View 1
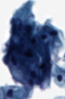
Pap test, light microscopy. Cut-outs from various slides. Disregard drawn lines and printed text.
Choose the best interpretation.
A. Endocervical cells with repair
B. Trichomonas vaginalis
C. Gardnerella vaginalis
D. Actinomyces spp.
C. Gardnerella vaginalis
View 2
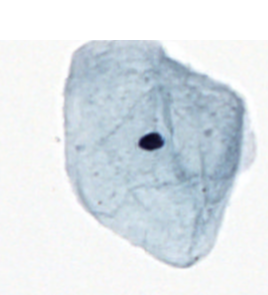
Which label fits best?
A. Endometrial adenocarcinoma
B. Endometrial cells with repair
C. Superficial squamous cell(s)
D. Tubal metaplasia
C. Superficial squamous cell(s)